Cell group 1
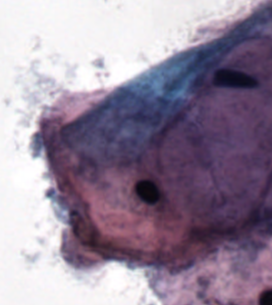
Papanicolaou-stained cervical cytology.
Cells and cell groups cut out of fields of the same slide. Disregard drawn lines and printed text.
Superficial squamous cell(s). Category: normal cellular component.
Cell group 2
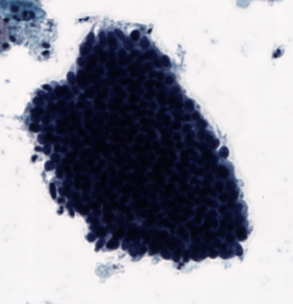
This shows adenocarcinoma in situ.
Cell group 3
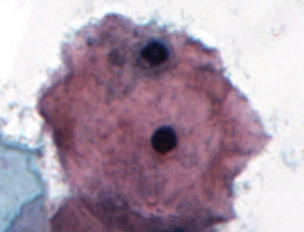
Interpretation: superficial squamous cell(s).
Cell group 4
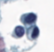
Interpretation: endocervical cell(s).